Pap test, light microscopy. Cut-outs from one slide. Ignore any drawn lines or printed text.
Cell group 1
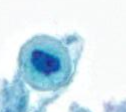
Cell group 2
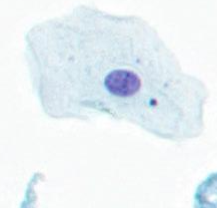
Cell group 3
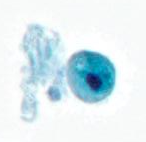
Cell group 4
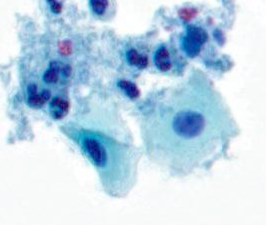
Cell group 1: parabasal cell(s)
Cell group 2: intermediate squamous cell(s)
Cell group 3: parabasal cell(s)
Cell group 4: intermediate squamous cell(s)